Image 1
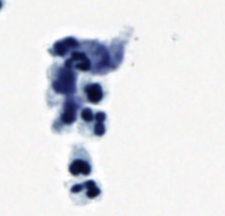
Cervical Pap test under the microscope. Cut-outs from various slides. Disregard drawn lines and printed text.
Finding: neutrophil(s)
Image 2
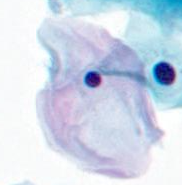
Finding: superficial squamous cell(s)
Category: normal cellular component
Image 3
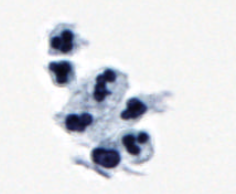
Finding: neutrophil(s)
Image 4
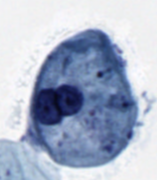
Finding: atypical squamous cells of undetermined significance (ASC-US)
Category: epithelial cell abnormality, squamous
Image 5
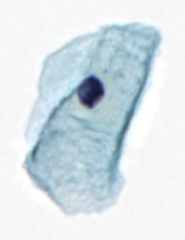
Finding: intermediate squamous cell(s)
Category: normal cellular component
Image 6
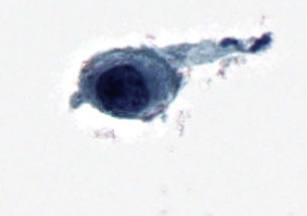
Finding: high-grade squamous intraepithelial lesion (HSIL)
Category: epithelial cell abnormality, squamous